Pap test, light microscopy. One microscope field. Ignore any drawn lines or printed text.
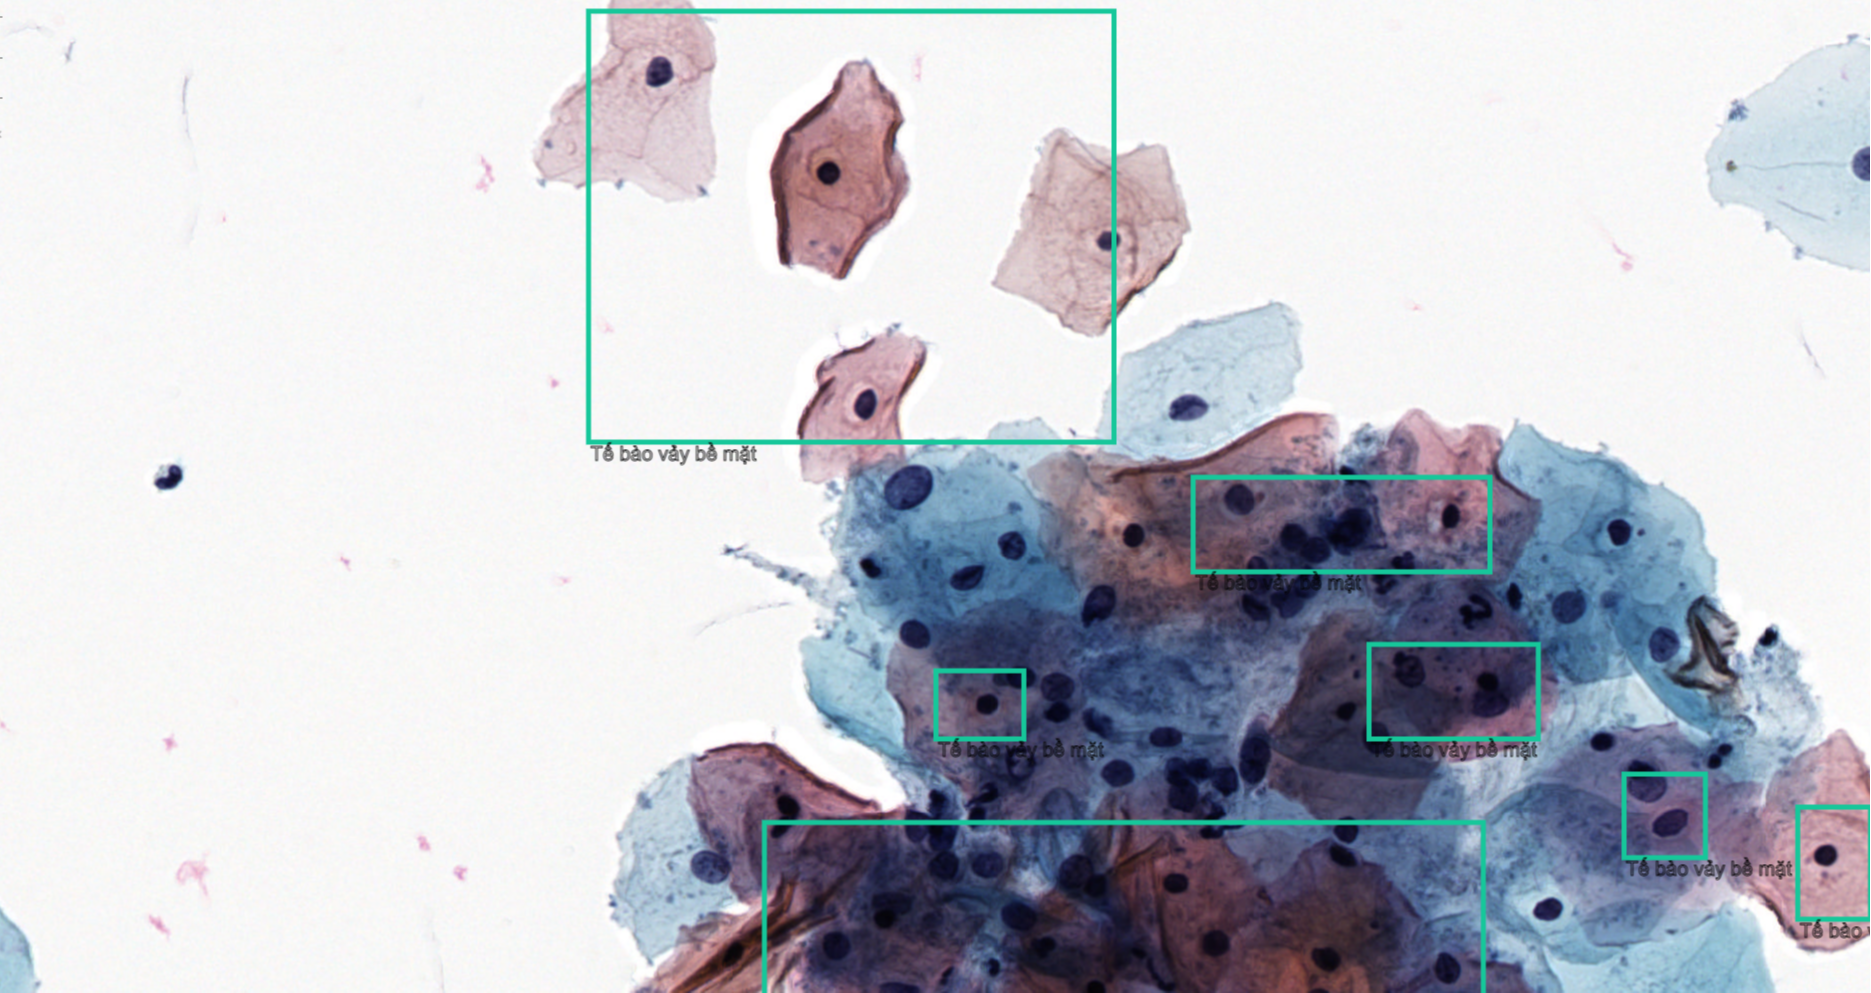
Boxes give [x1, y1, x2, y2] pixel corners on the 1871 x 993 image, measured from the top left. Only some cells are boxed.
Superficial squamous cell(s) at [527, 0, 734, 223]
Superficial squamous cell(s) at [666, 713, 925, 891]
Superficial squamous cell(s) at [750, 40, 936, 276]
Superficial squamous cell(s) at [778, 313, 965, 500]
Superficial squamous cell(s) at [1002, 100, 1194, 346]
Intermediate squamous cell(s) at [1090, 293, 1332, 482]
Superficial squamous cell(s) at [1479, 403, 1743, 654]